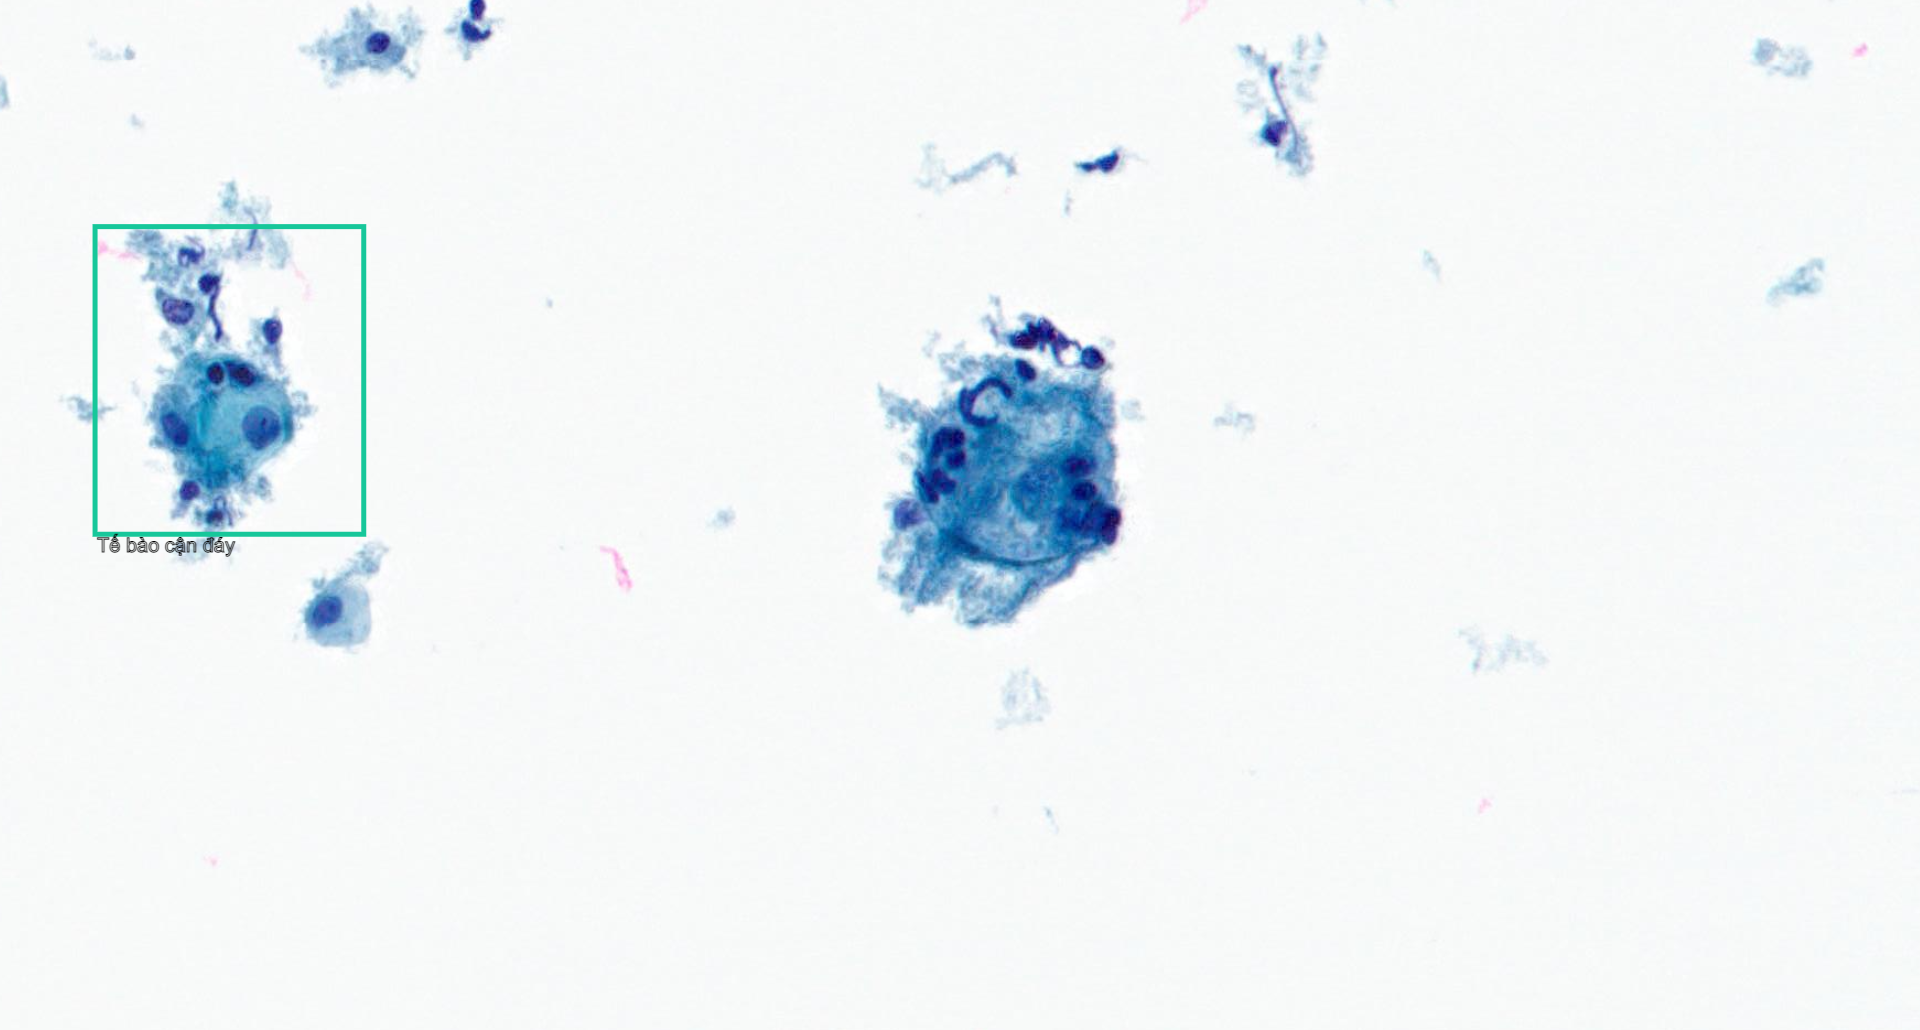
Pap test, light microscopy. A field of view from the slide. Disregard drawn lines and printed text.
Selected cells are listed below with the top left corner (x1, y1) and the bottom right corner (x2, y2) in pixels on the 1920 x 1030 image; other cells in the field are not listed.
1. Parabasal cell(s): x1=95, y1=227, x2=364, y2=534